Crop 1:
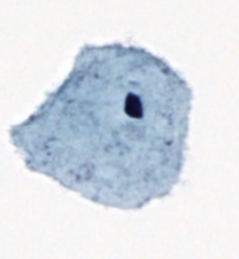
Pap test, light microscopy.
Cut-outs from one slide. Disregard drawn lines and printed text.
This shows superficial squamous cell(s).
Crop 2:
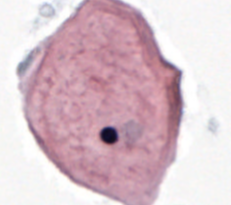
Read as superficial squamous cell(s).
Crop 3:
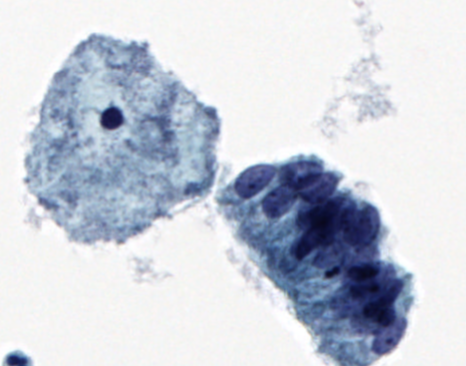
Seen here: intermediate squamous cell(s) (category: normal cellular component).
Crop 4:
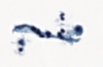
This shows neutrophil(s).